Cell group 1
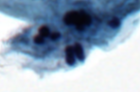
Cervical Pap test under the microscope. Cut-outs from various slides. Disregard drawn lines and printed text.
Polymorphonuclear neutrophil(s).
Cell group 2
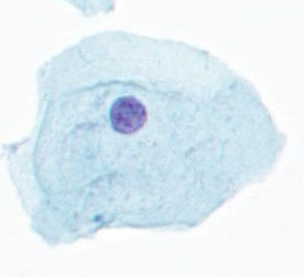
This shows intermediate squamous cell(s).
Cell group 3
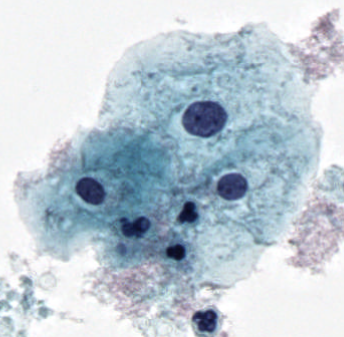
Intermediate squamous cell(s).
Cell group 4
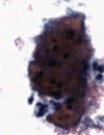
Seen here: Gardnerella vaginalis (category: organism).
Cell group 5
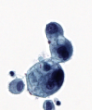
Interpretation: atypical squamous cells, cannot exclude HSIL (ASC-H).